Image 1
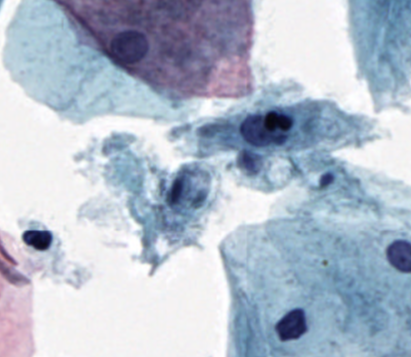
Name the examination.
Gynecologic cytology (Pap test).
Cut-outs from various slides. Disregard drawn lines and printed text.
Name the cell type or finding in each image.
Seen here: Trichomonas vaginalis (category: organism).
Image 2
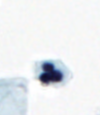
Read as neutrophil(s).
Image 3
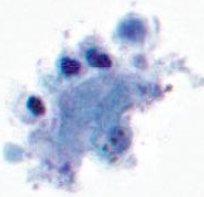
Trichomonas vaginalis.
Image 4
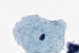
Intermediate squamous cell(s). Category: normal cellular component.
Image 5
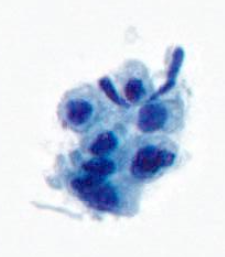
Interpretation: endocervical cell(s).
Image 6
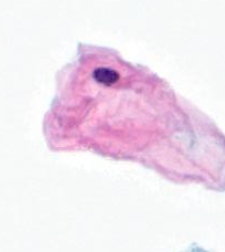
Read as superficial squamous cell(s).